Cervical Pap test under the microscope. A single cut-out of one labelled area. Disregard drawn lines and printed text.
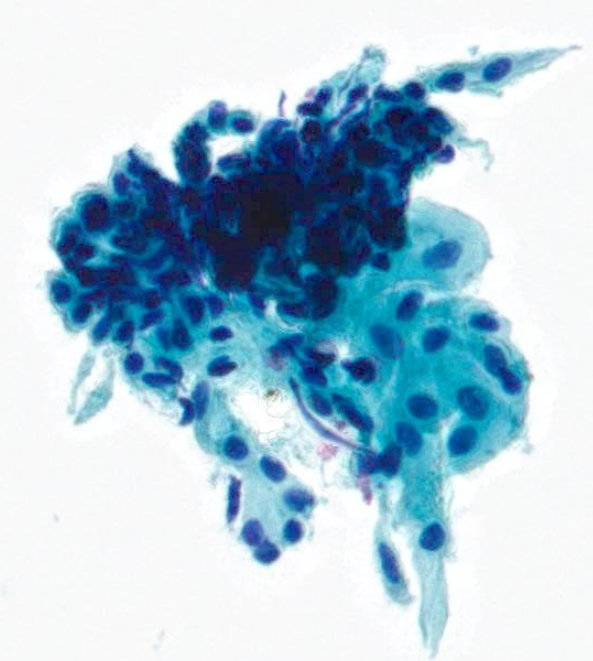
Squamous metaplasia. Category: non-neoplastic finding.